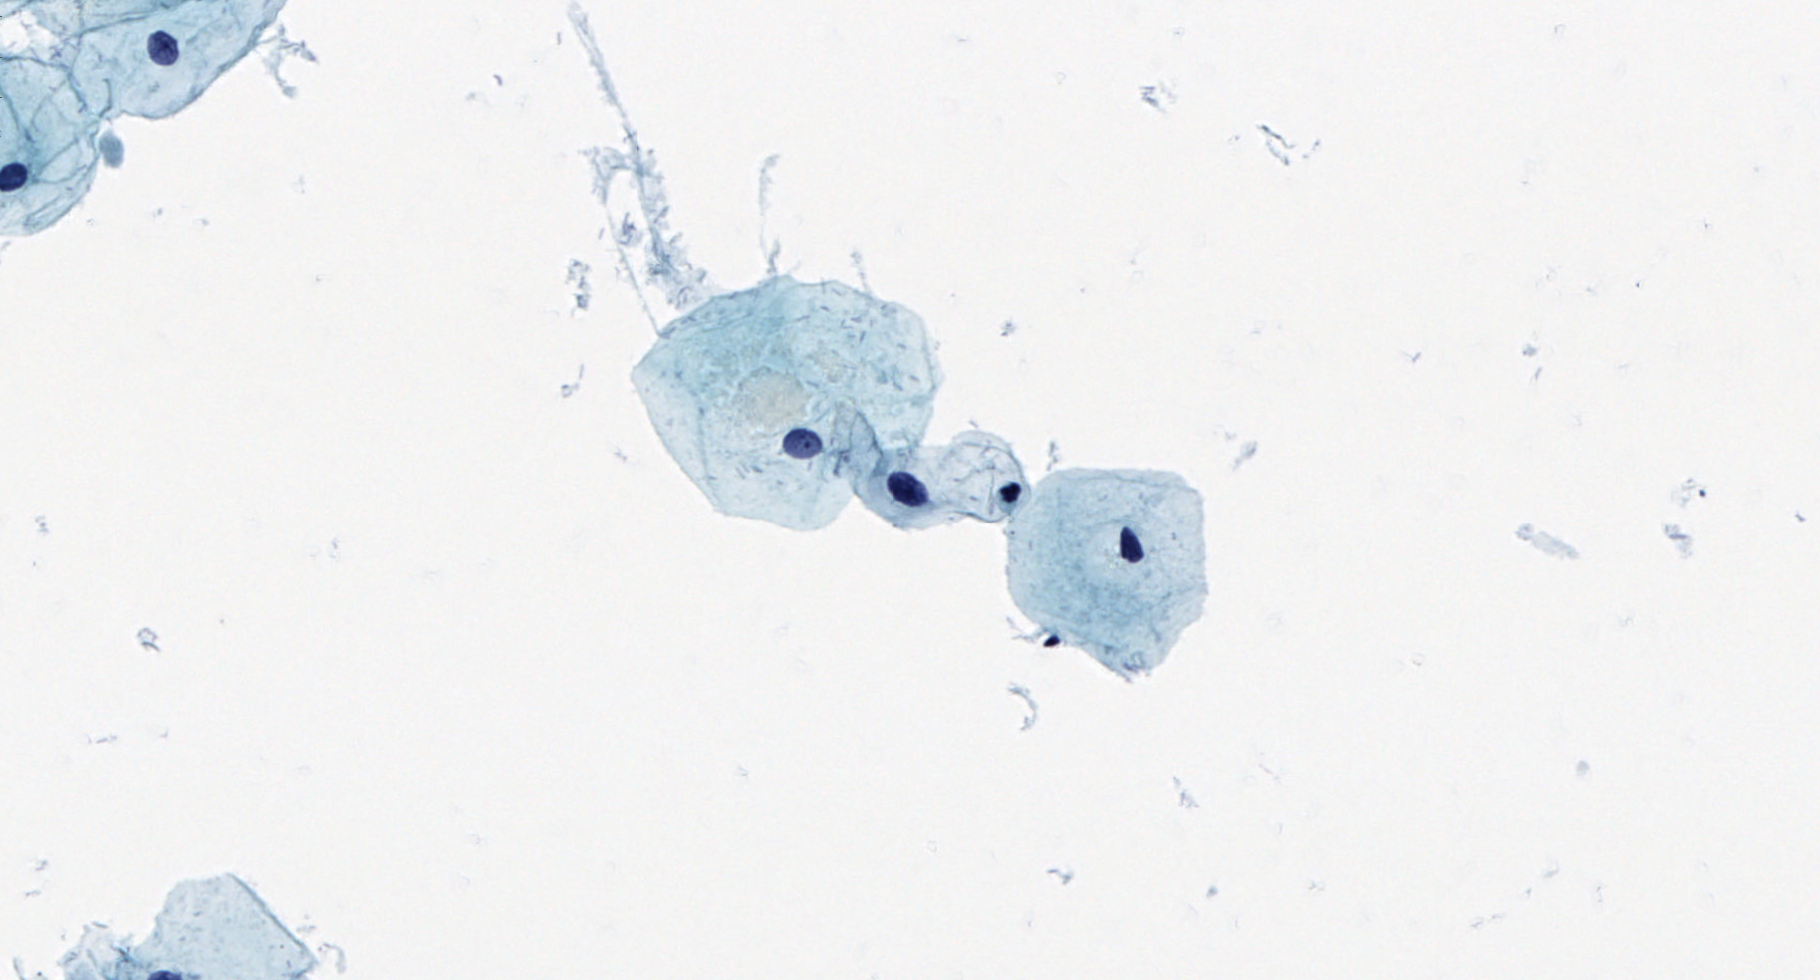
Papanicolaou-stained cervical cytology.
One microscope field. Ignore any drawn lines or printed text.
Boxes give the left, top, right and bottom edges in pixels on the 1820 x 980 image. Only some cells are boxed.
1. Superficial squamous cell(s): left=584, top=226, right=1049, bottom=557
2. Intermediate squamous cell(s): left=601, top=262, right=943, bottom=561